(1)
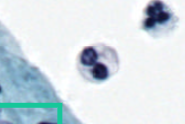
Pap test, light microscopy.
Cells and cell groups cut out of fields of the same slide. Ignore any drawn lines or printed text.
Interpretation: polymorphonuclear neutrophil(s).
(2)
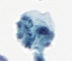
This shows intermediate squamous cell(s).